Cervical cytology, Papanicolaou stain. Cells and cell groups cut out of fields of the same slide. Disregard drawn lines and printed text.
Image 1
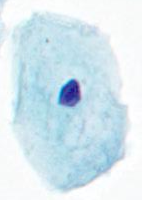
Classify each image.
Interpretation: intermediate squamous cell(s).
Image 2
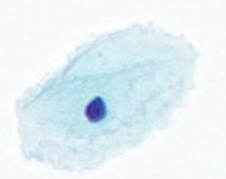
This shows intermediate squamous cell(s).
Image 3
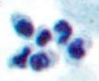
Interpretation: polymorphonuclear neutrophil(s).
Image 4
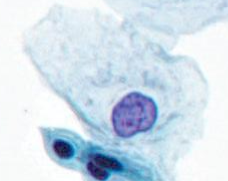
Read as atypical squamous cells of undetermined significance (ASC-US).
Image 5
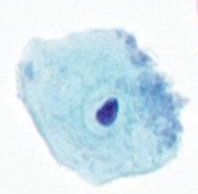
The finding here is superficial squamous cell(s).